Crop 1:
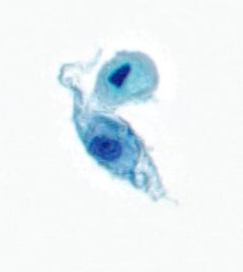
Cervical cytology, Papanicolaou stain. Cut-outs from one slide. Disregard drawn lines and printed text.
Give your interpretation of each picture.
This shows squamous metaplasia.
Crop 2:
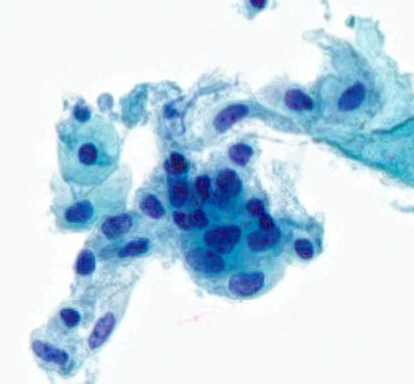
Interpretation: parabasal cell(s).
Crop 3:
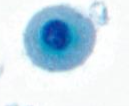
Parabasal cell(s).
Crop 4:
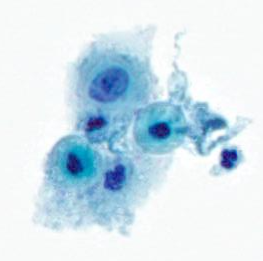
Squamous metaplasia. Category: non-neoplastic finding.
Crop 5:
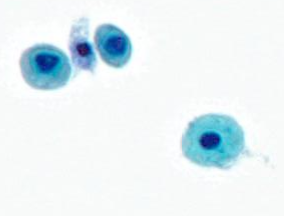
Parabasal cell(s).
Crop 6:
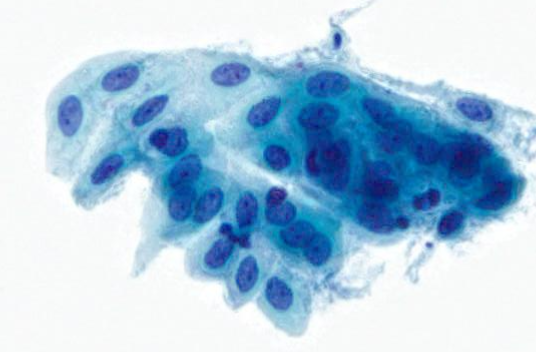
Seen here: parabasal cell(s) (category: normal cellular component).